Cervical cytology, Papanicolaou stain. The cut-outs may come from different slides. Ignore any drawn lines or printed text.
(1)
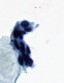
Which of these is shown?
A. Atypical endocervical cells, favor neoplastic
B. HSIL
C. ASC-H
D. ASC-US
C. ASC-H
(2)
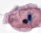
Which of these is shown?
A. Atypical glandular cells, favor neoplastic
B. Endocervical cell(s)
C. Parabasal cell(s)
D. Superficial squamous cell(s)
D. Superficial squamous cell(s)